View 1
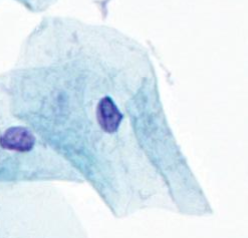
Cervical Pap test under the microscope.
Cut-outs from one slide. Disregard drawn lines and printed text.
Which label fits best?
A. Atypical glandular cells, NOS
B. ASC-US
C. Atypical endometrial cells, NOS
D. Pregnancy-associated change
B. ASC-US
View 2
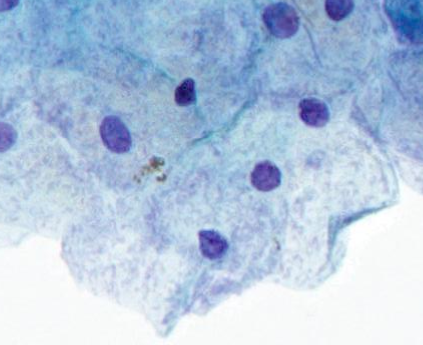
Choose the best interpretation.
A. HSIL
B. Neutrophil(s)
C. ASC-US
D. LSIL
D. LSIL